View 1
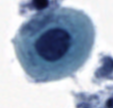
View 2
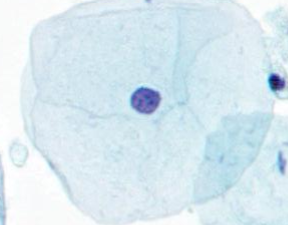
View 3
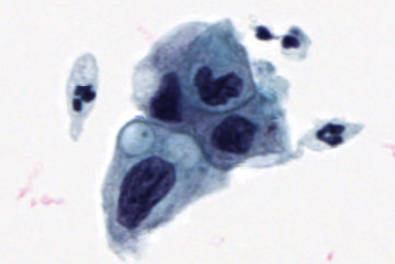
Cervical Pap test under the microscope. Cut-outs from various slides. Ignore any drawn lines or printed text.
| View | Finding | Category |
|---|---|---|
| 1 | parabasal cell(s) | normal cellular component |
| 2 | intermediate squamous cell(s) | normal cellular component |
| 3 | HSIL | epithelial cell abnormality, squamous |